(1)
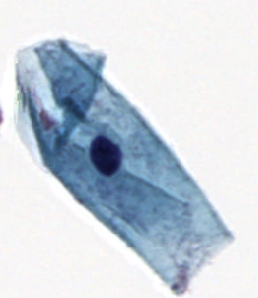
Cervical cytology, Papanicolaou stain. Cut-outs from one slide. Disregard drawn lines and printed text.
{"finding": "superficial squamous cell(s)", "category": "normal cellular component"}
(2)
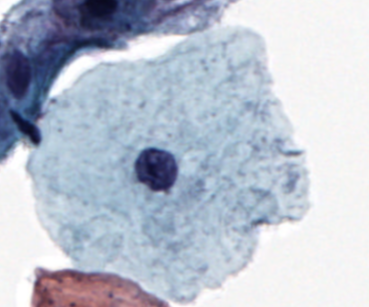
{"finding": "intermediate squamous cell(s)", "category": "normal cellular component"}
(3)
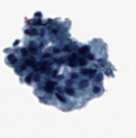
{"finding": "endocervical cell(s)", "category": "normal cellular component"}
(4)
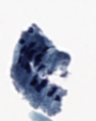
{"finding": "endocervical cell(s)", "category": "normal cellular component"}
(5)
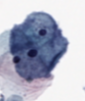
{"finding": "Gardnerella vaginalis", "category": "organism"}
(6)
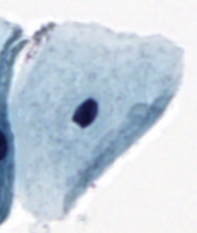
{"finding": "superficial squamous cell(s)", "category": "normal cellular component"}